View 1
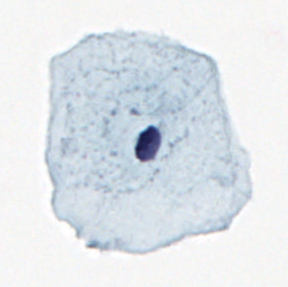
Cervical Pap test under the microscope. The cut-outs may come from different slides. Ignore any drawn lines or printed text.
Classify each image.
Superficial squamous cell(s). Category: normal cellular component.
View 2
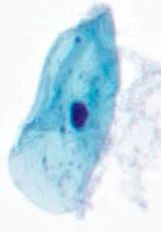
Interpretation: superficial squamous cell(s).
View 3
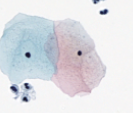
Interpretation: superficial squamous cell(s).
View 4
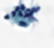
Seen here: squamous metaplasia (category: non-neoplastic finding).